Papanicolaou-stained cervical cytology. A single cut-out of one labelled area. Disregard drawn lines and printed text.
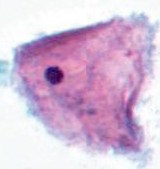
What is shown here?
Interpretation: superficial squamous cell(s).